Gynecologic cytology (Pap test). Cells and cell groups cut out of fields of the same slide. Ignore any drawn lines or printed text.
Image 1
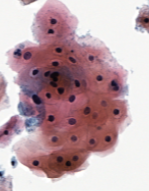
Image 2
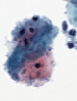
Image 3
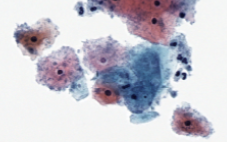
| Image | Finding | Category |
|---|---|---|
| 1 | keratotic change | non-neoplastic finding |
| 2 | shift in flora suggestive of bacterial vaginosis | organism |
| 3 | shift in flora suggestive of bacterial vaginosis | organism |